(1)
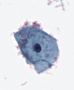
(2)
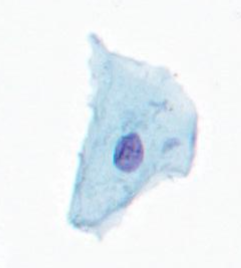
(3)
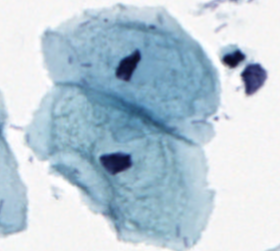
Gynecologic cytology (Pap test).
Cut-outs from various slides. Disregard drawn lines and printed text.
Image 1: intermediate squamous cell(s)
Image 2: intermediate squamous cell(s)
Image 3: superficial squamous cell(s)